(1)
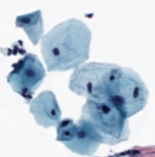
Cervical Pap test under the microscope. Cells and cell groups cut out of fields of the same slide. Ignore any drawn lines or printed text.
Seen here: intermediate squamous cell(s) (category: normal cellular component).
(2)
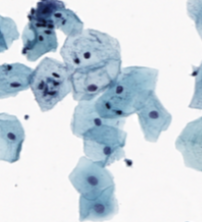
Read as intermediate squamous cell(s).